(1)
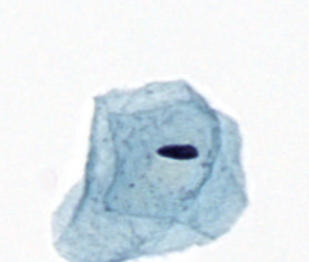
Gynecologic cytology (Pap test).
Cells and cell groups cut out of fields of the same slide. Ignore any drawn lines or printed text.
Read as superficial squamous cell(s).
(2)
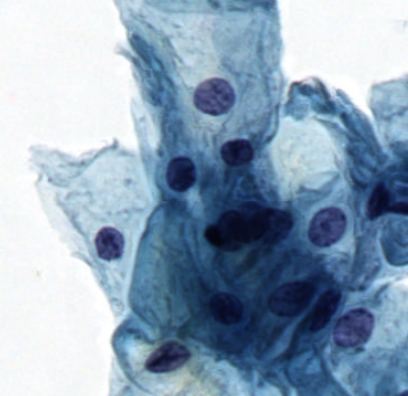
Intermediate squamous cell(s). Category: normal cellular component.
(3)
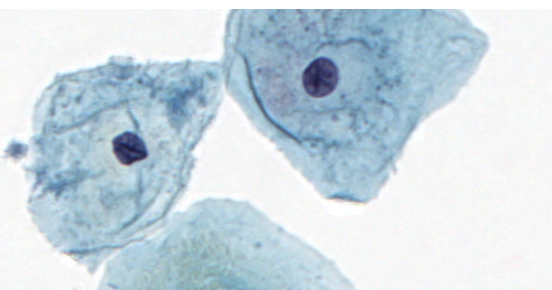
This shows intermediate squamous cell(s).
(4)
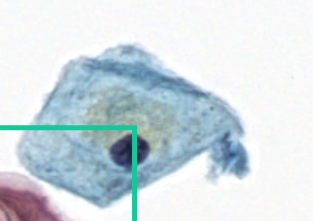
Intermediate squamous cell(s).
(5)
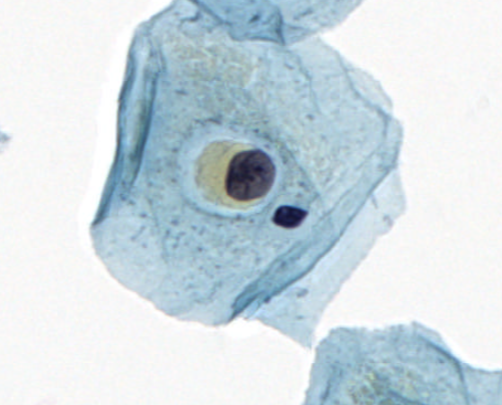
Intermediate squamous cell(s). Category: normal cellular component.
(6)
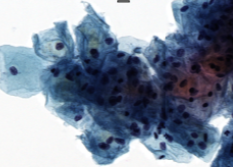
Intermediate squamous cell(s).